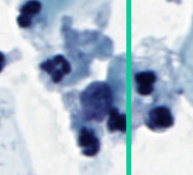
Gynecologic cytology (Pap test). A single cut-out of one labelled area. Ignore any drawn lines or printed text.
Finding: polymorphonuclear neutrophil(s)